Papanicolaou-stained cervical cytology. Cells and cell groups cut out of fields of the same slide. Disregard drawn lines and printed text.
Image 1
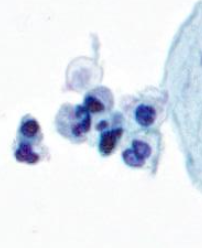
The finding here is polymorphonuclear neutrophil(s).
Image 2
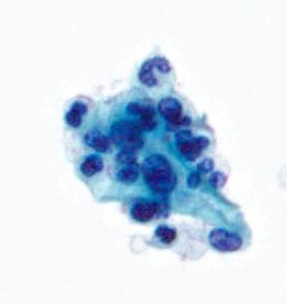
Read as polymorphonuclear neutrophil(s).
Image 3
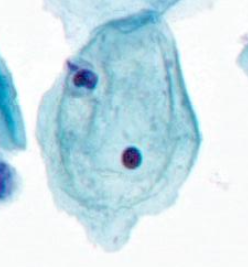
Seen here: superficial squamous cell(s) (category: normal cellular component).
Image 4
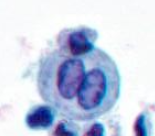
This shows atypical squamous cells, cannot exclude HSIL (ASC-H).
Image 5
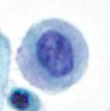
Interpretation: atypical squamous cells, cannot exclude HSIL (ASC-H).
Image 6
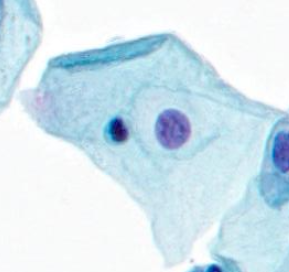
Read as intermediate squamous cell(s).